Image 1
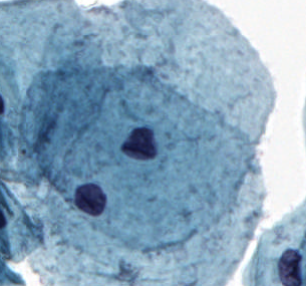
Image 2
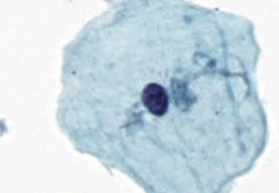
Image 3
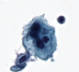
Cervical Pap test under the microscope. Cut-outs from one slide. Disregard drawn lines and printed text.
Image 1: superficial squamous cell(s)
Image 2: superficial squamous cell(s)
Image 3: atypical squamous cells of undetermined significance (ASC-US)